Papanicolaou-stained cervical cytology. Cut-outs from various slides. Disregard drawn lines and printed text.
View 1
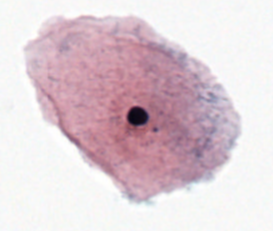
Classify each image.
This shows superficial squamous cell(s).
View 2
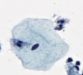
Seen here: intermediate squamous cell(s) (category: normal cellular component).
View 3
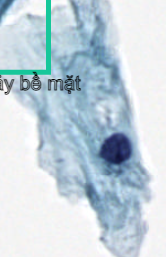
Intermediate squamous cell(s). Category: normal cellular component.
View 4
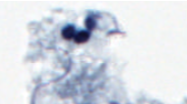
The finding here is neutrophil(s).
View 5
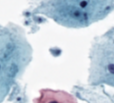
Seen here: Trichomonas vaginalis (category: organism).